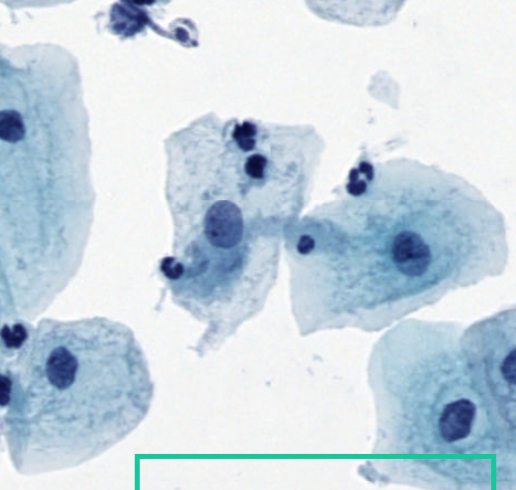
Cervical cytology, Papanicolaou stain.
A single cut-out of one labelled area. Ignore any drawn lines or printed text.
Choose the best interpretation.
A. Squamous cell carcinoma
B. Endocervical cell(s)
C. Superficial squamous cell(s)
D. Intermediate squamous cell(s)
D. Intermediate squamous cell(s)